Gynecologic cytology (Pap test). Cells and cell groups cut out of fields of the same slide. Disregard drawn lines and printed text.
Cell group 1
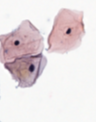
{"finding": "superficial squamous cell(s)", "category": "normal cellular component"}
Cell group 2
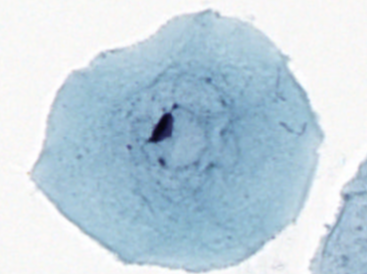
{"finding": "superficial squamous cell(s)", "category": "normal cellular component"}
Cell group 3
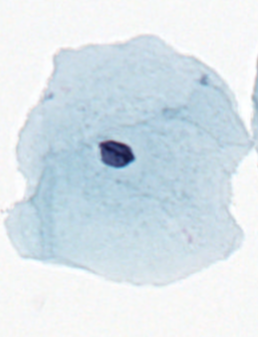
{"finding": "superficial squamous cell(s)", "category": "normal cellular component"}
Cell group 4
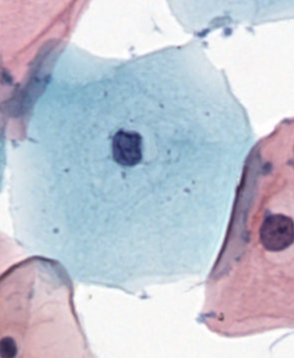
{"finding": "intermediate squamous cell(s)", "category": "normal cellular component"}
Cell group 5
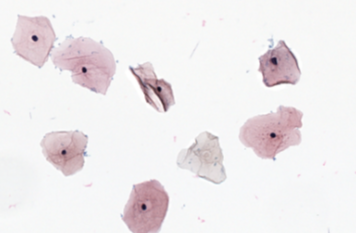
{"finding": "superficial squamous cell(s)", "category": "normal cellular component"}